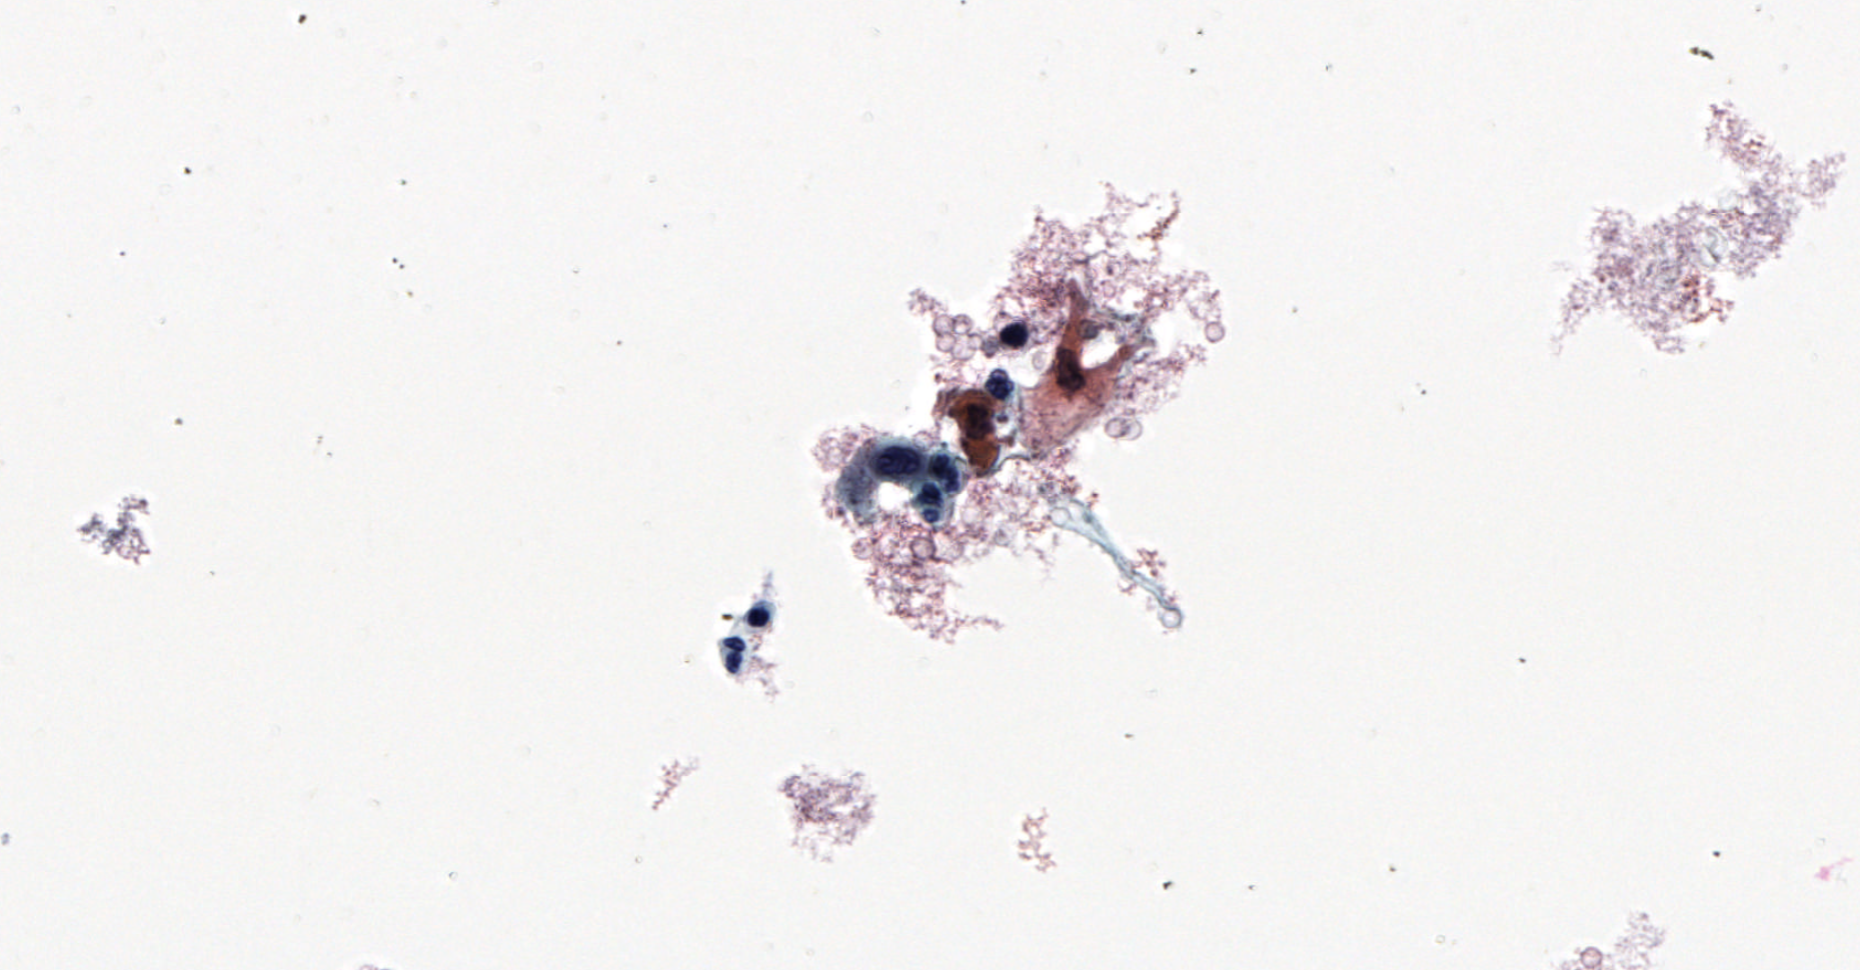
Cervical Pap test under the microscope.
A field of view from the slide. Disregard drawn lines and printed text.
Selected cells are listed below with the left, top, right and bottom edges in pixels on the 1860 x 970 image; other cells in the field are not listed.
- left=656, top=568, right=792, bottom=694: ASC-H
- left=806, top=219, right=1203, bottom=599: HSIL